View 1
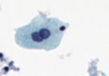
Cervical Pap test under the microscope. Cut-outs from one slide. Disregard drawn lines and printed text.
Finding: low-grade squamous intraepithelial lesion (LSIL)
Category: epithelial cell abnormality, squamous
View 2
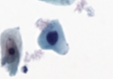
Finding: low-grade squamous intraepithelial lesion (LSIL)
Category: epithelial cell abnormality, squamous
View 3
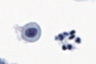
Finding: ASC-H
Category: epithelial cell abnormality, squamous
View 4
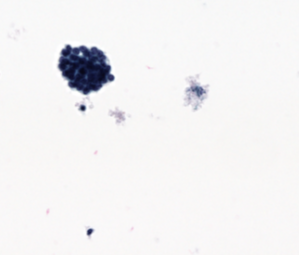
Finding: endometrial cells
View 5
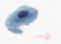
Finding: squamous metaplasia
Category: non-neoplastic finding